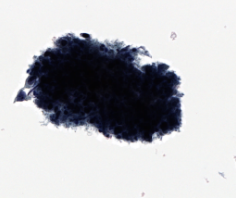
Cervical Pap test under the microscope.
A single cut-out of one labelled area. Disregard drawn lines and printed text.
{"finding": "HSIL", "category": "epithelial cell abnormality, squamous"}